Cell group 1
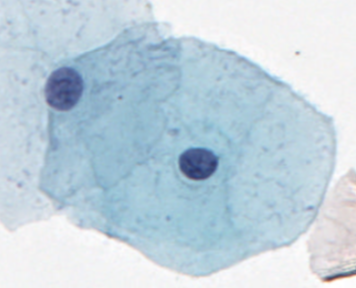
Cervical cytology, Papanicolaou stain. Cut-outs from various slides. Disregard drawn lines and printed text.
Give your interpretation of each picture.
Interpretation: intermediate squamous cell(s).
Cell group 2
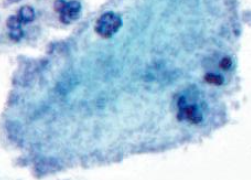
Gardnerella vaginalis (shift in flora suggestive of bacterial vaginosis). Category: organism.